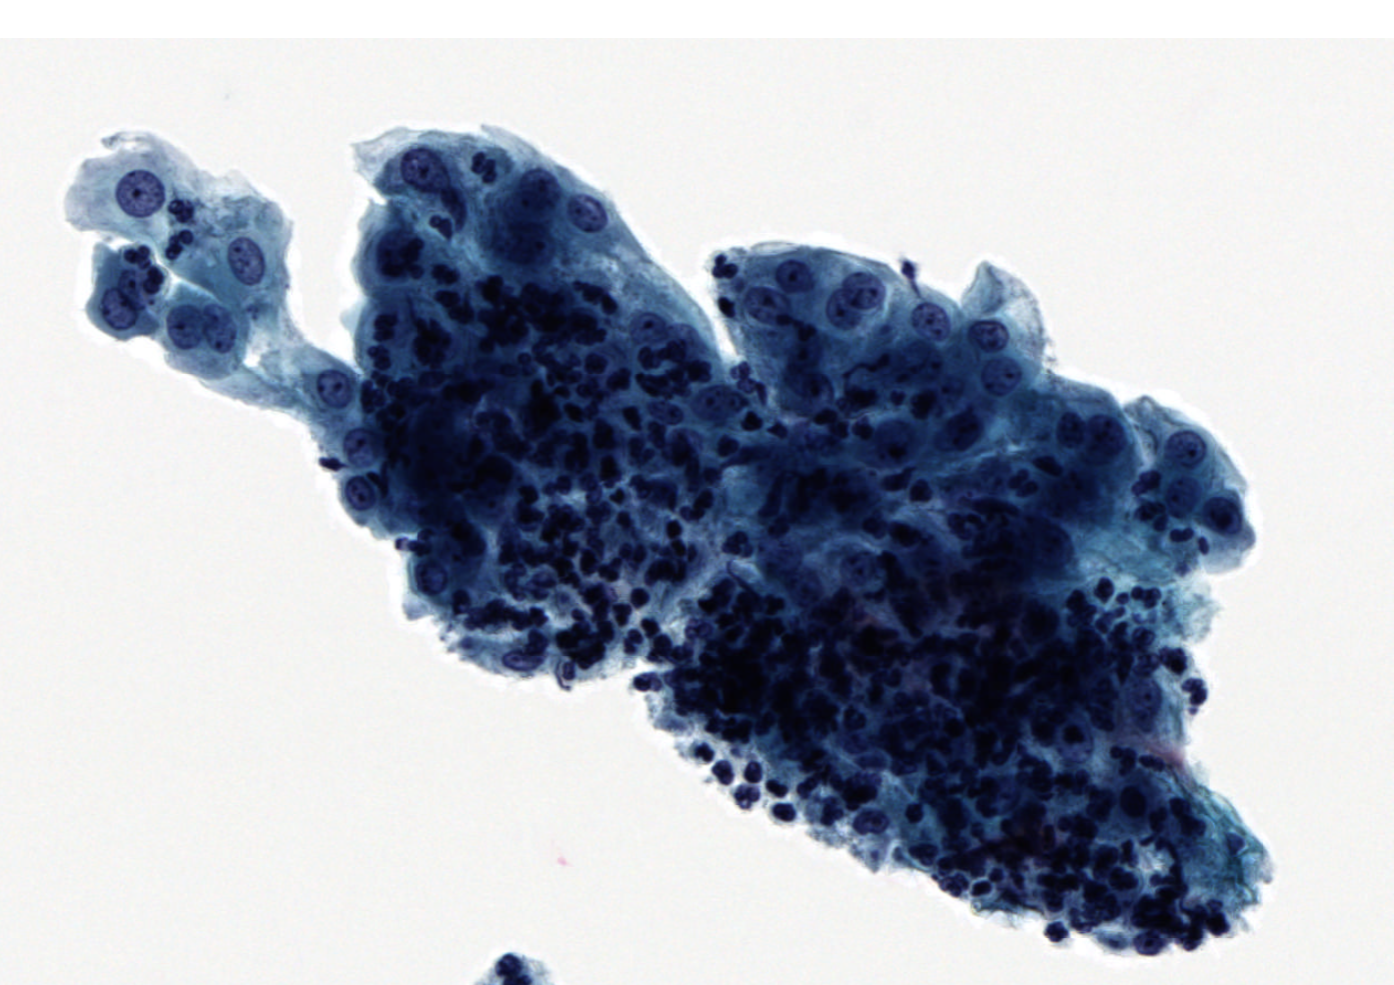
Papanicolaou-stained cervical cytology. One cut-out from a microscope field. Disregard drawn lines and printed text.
Interpretation: endocervical cells with repair.